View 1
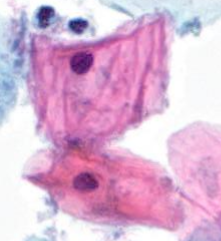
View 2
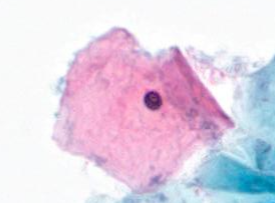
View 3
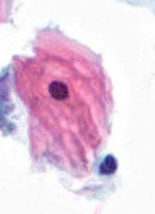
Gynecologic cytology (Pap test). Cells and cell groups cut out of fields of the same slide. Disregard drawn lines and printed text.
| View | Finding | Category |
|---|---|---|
| 1 | superficial squamous cell(s) | normal cellular component |
| 2 | superficial squamous cell(s) | normal cellular component |
| 3 | superficial squamous cell(s) | normal cellular component |